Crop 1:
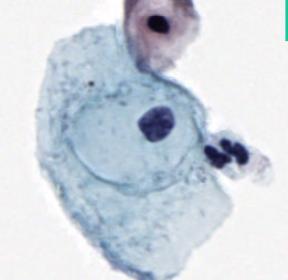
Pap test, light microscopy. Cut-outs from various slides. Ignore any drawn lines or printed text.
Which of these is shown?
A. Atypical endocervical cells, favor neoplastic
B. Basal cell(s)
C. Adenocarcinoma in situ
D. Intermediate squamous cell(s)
D. Intermediate squamous cell(s)
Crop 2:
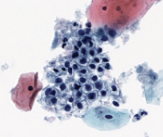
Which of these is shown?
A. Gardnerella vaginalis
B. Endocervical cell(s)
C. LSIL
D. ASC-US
B. Endocervical cell(s)
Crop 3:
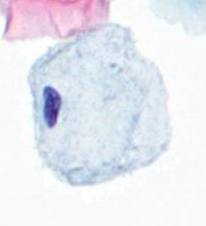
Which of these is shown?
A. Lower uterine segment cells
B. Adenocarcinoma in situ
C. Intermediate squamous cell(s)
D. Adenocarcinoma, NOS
C. Intermediate squamous cell(s)